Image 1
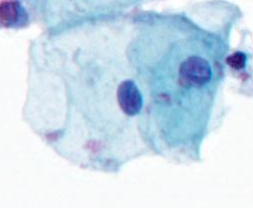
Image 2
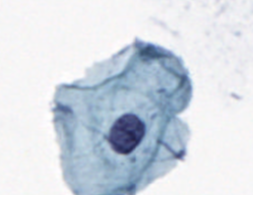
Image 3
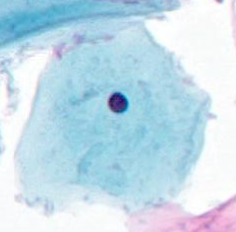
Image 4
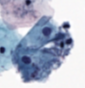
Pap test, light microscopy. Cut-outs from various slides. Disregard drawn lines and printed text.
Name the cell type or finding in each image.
Image 1: intermediate squamous cell(s)
Image 2: intermediate squamous cell(s)
Image 3: superficial squamous cell(s)
Image 4: Gardnerella vaginalis (shift in flora suggestive of bacterial vaginosis)